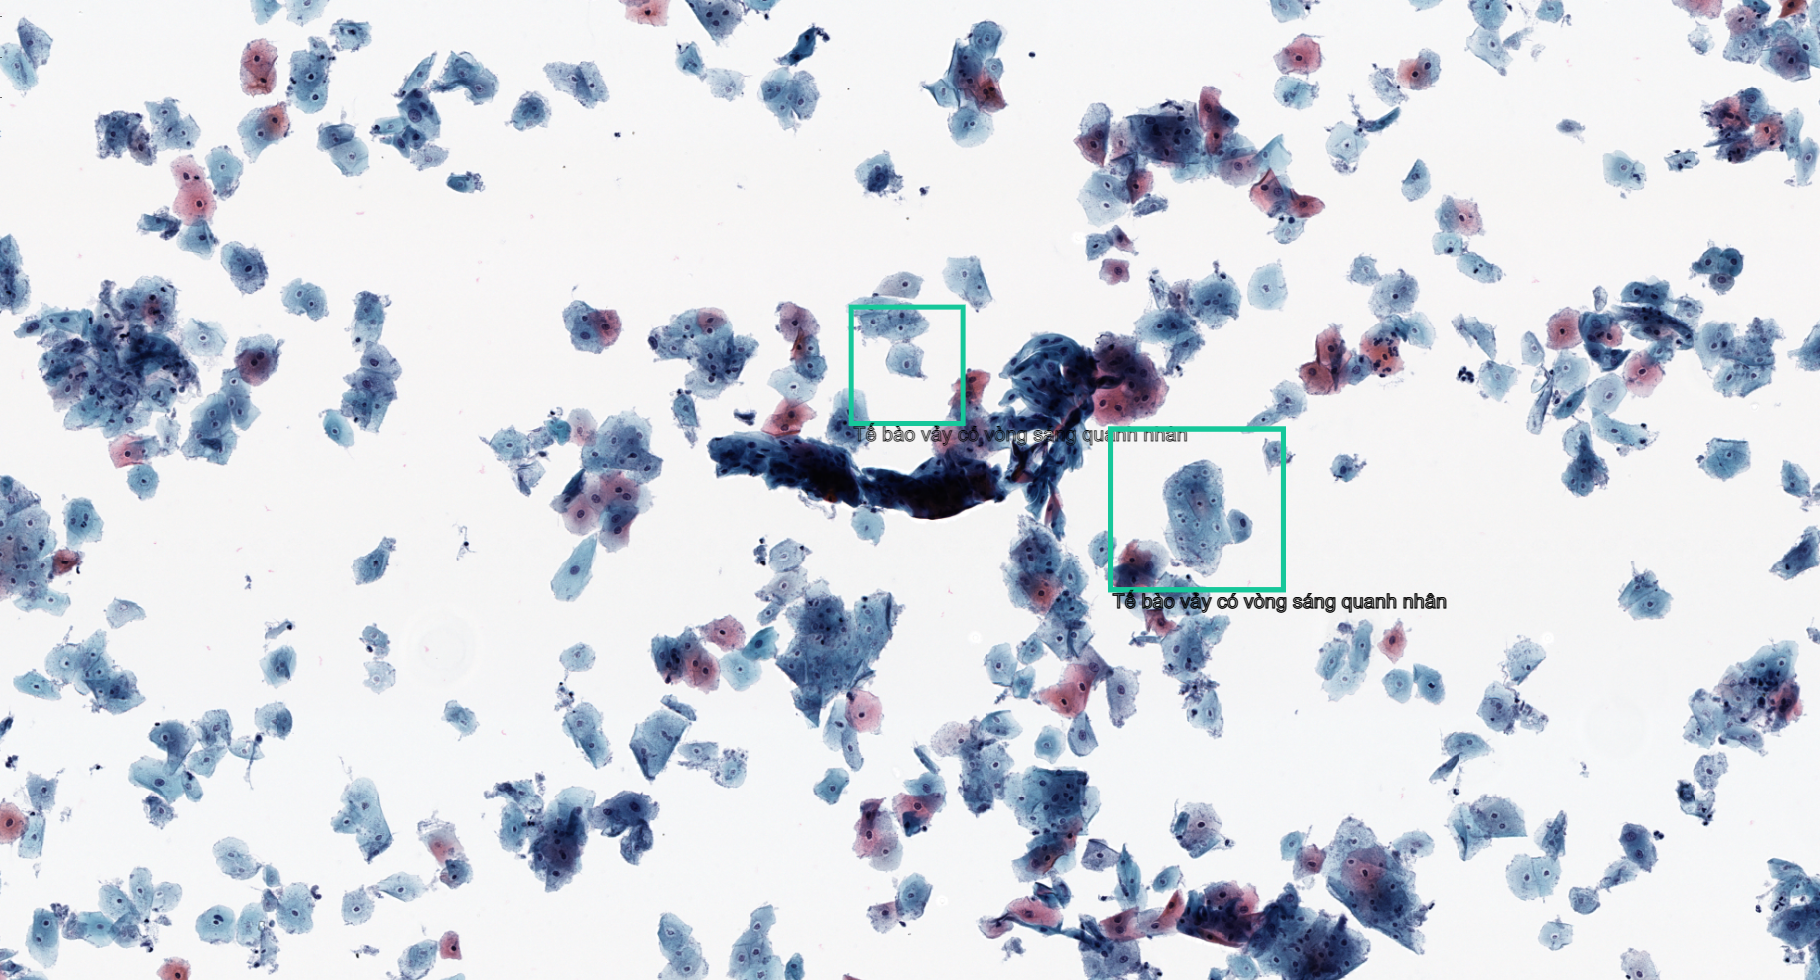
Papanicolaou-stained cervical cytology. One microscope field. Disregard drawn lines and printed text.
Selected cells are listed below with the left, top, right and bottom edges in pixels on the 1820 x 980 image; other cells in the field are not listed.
1. Atypical squamous cells of undetermined significance (ASC-US): left=360, top=65, right=478, bottom=166
2. Squamous cell(s) with a perinuclear halo: left=851, top=307, right=963, bottom=423
3. Squamous cell(s) with a perinuclear halo: left=1111, top=429, right=1283, bottom=590
4. Atypical squamous cells of undetermined significance (ASC-US): left=1286, top=88, right=1406, bottom=202